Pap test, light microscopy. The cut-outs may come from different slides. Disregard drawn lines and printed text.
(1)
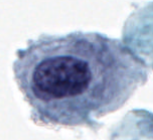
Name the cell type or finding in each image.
The finding here is atypical squamous cells, cannot exclude HSIL (ASC-H).
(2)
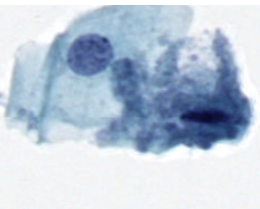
Read as shift in flora suggestive of bacterial vaginosis.
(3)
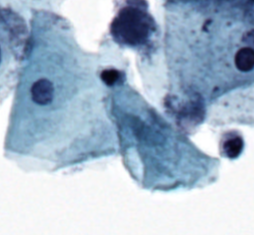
The finding here is intermediate squamous cell(s).
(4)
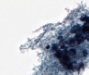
Fungal organisms morphologically consistent with Candida spp.
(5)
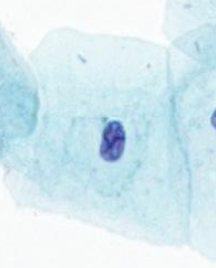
Superficial squamous cell(s).
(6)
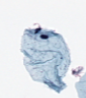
Intermediate squamous cell(s). Category: normal cellular component.
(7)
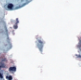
The finding here is Trichomonas vaginalis.
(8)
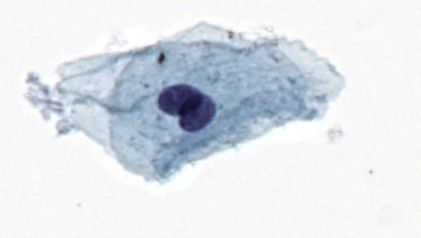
Interpretation: intermediate squamous cell(s).